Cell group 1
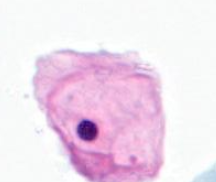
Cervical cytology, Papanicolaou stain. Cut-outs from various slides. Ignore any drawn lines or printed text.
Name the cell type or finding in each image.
Seen here: superficial squamous cell(s) (category: normal cellular component).
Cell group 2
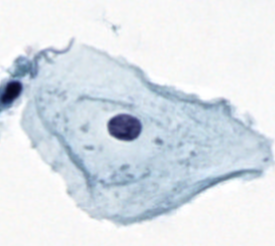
This shows intermediate squamous cell(s).
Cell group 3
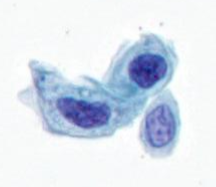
Read as HSIL.
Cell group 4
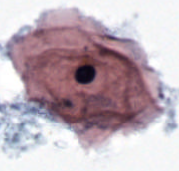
Superficial squamous cell(s). Category: normal cellular component.
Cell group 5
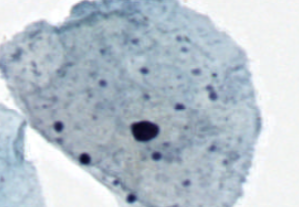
Superficial squamous cell(s).
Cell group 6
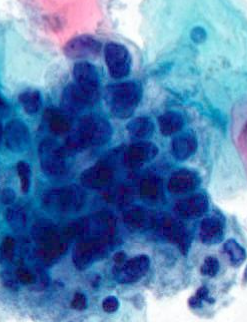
Interpretation: endocervical cell(s).
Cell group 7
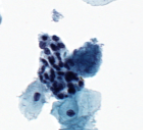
Neutrophil(s).
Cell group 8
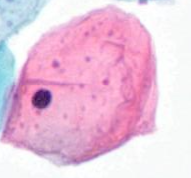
Seen here: superficial squamous cell(s) (category: normal cellular component).